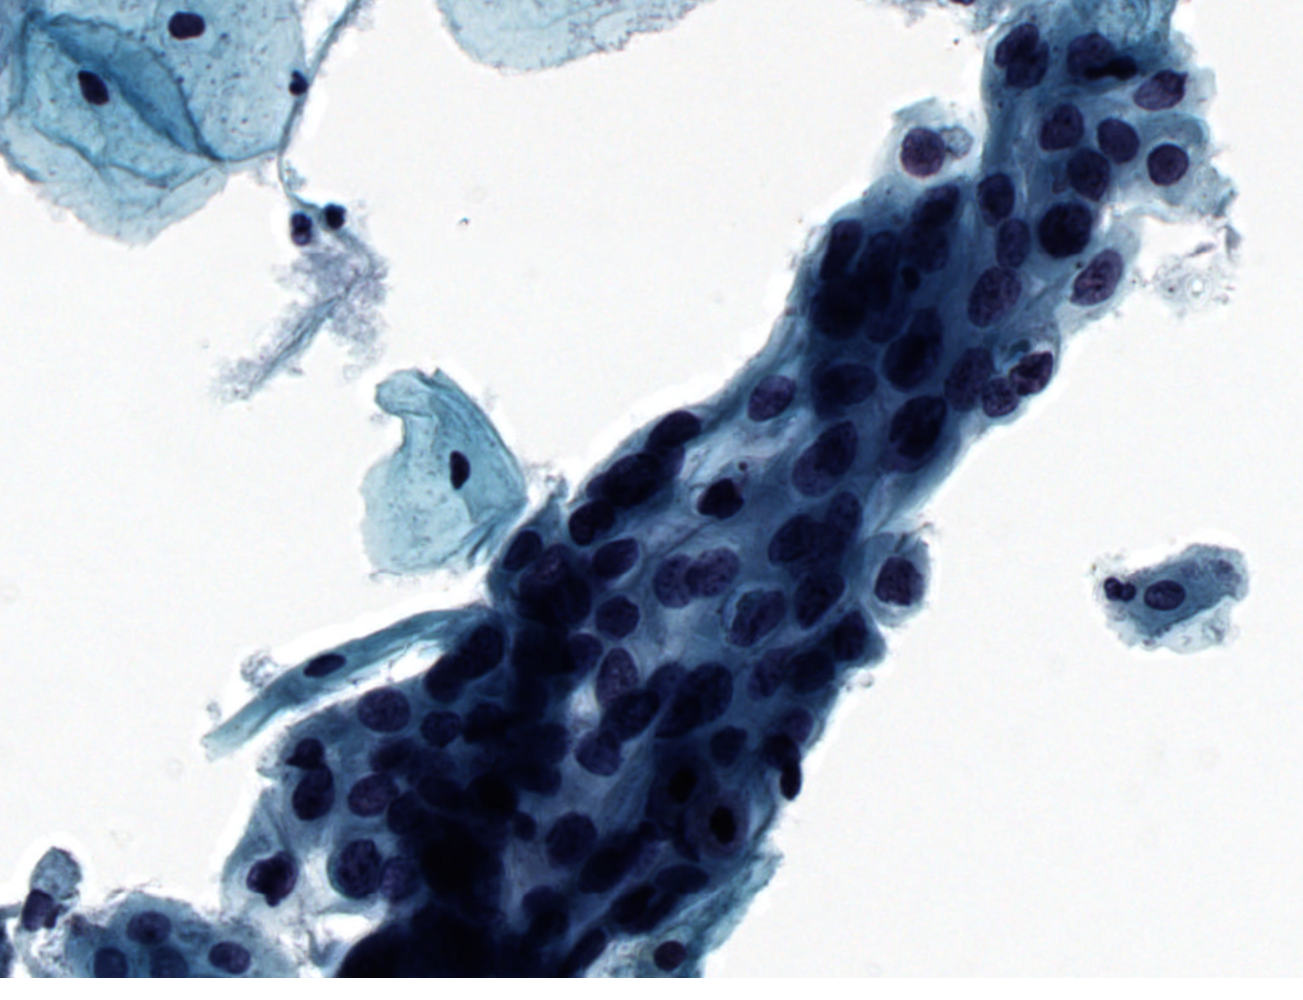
Gynecologic cytology (Pap test).
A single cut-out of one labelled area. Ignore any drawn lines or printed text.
Finding: atypical squamous cells of undetermined significance (ASC-US)
Category: epithelial cell abnormality, squamous